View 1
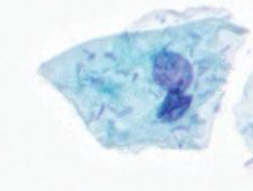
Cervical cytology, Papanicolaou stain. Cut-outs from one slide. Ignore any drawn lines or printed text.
Seen here: intermediate squamous cell(s) (category: normal cellular component).
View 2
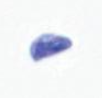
Interpretation: lymphocyte(s).
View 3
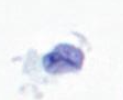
Read as lymphocyte(s).
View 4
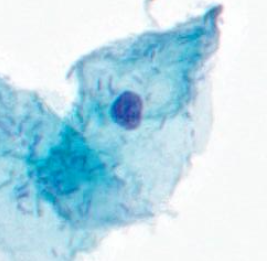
Intermediate squamous cell(s). Category: normal cellular component.
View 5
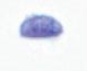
This shows lymphocyte(s).
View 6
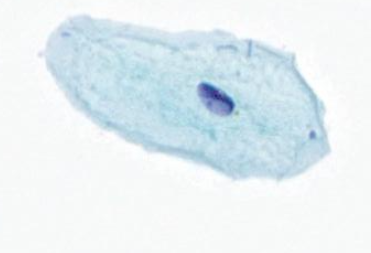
This shows intermediate squamous cell(s).